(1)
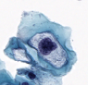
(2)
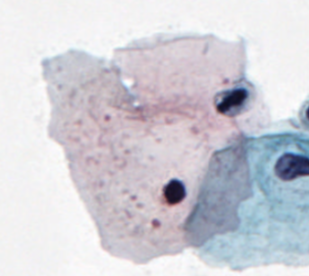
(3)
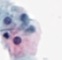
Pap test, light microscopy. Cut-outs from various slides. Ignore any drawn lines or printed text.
{"image_1": "LSIL", "image_2": "superficial squamous cell(s)", "image_3": "Trichomonas vaginalis"}